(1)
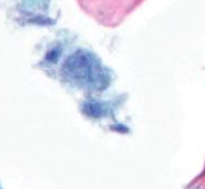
Gynecologic cytology (Pap test).
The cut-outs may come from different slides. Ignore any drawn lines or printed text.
Seen here: Trichomonas vaginalis (category: organism).
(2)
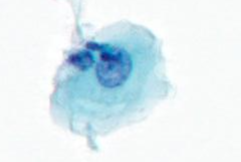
Read as intermediate squamous cell(s).
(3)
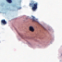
The finding here is superficial squamous cell(s).
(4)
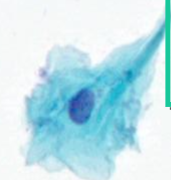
Interpretation: intermediate squamous cell(s).
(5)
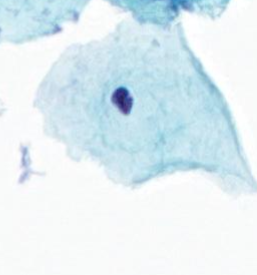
Superficial squamous cell(s).